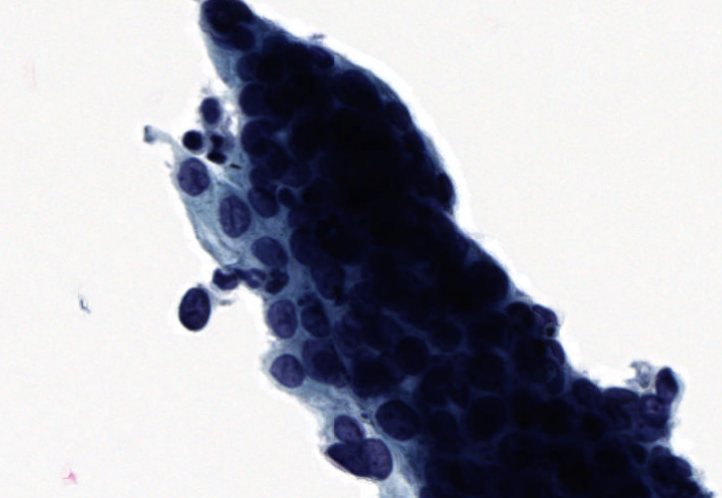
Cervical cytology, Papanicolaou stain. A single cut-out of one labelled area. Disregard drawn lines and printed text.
ASC-H. Category: epithelial cell abnormality, squamous.